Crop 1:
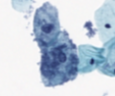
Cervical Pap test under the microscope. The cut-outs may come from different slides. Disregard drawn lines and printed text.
This shows Gardnerella vaginalis (shift in flora suggestive of bacterial vaginosis).
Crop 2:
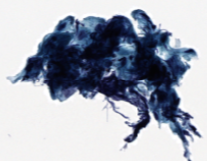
Seen here: squamous cell(s) with repair (category: non-neoplastic finding).